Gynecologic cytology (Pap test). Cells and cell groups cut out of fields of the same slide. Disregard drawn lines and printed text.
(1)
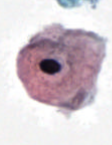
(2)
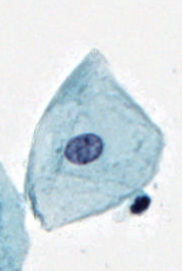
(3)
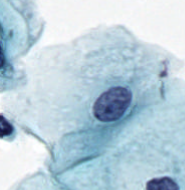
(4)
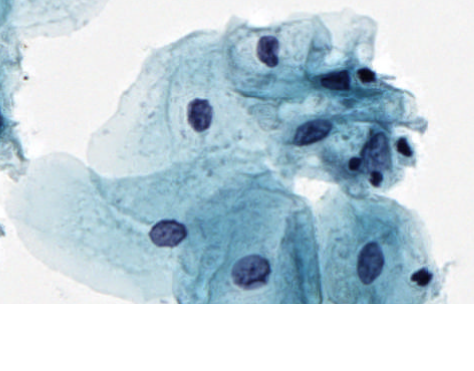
Image 1: superficial squamous cell(s)
Image 2: intermediate squamous cell(s)
Image 3: intermediate squamous cell(s)
Image 4: intermediate squamous cell(s)